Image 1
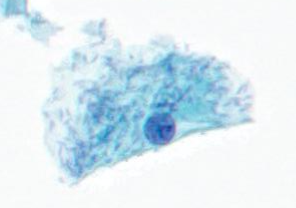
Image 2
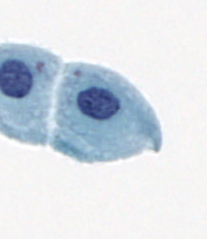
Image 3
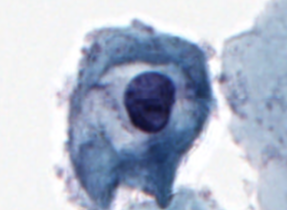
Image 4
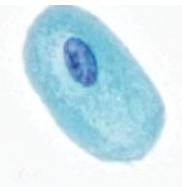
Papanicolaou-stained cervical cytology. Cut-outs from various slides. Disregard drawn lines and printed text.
Image 1: intermediate squamous cell(s)
Image 2: parabasal cell(s)
Image 3: low-grade squamous intraepithelial lesion (LSIL)
Image 4: parabasal cell(s)